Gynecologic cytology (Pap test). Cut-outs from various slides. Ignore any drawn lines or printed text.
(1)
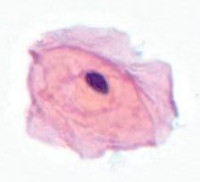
Seen here: superficial squamous cell(s) (category: normal cellular component).
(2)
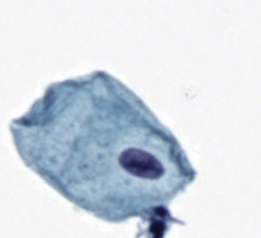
Interpretation: intermediate squamous cell(s).
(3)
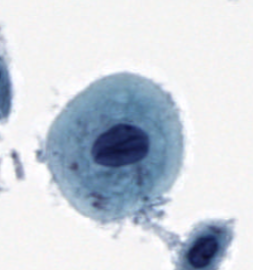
Parabasal cell(s). Category: normal cellular component.
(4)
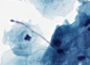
Seen here: Candida spp. (category: organism).